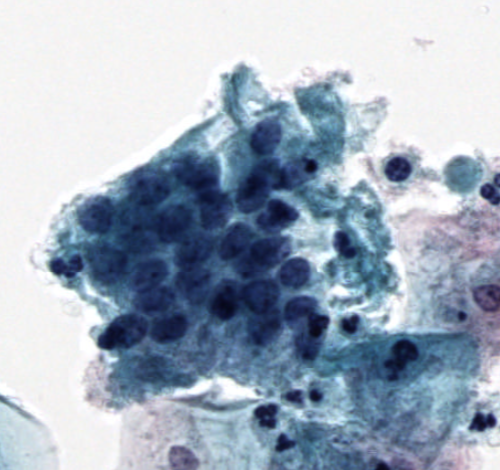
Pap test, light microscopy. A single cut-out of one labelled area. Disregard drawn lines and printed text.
The finding here is atypical endocervical cells, NOS.